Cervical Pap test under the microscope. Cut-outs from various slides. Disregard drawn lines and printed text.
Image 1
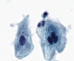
Seen here: ASC-US (category: epithelial cell abnormality, squamous).
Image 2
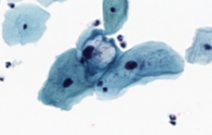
This shows low-grade squamous intraepithelial lesion (LSIL).
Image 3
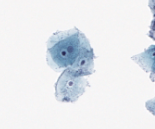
The finding here is squamous cell(s) with a perinuclear halo.
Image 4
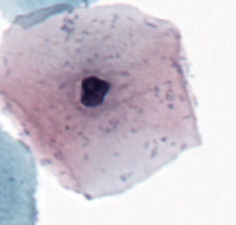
Seen here: superficial squamous cell(s) (category: normal cellular component).
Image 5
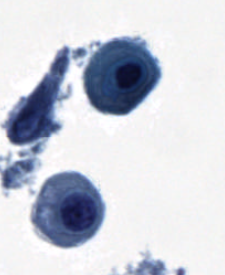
Parabasal cell(s).
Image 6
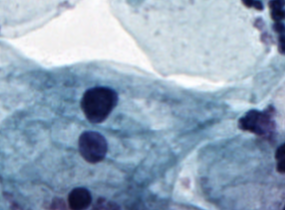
Intermediate squamous cell(s).